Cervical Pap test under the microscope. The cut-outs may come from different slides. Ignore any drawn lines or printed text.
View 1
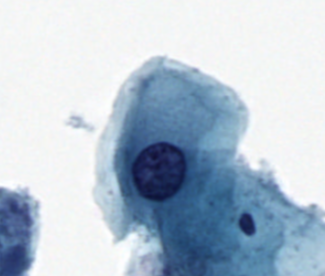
Finding: ASC-US
Category: epithelial cell abnormality, squamous
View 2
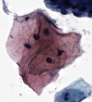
Finding: superficial squamous cell(s)
Category: normal cellular component
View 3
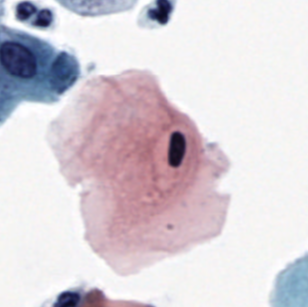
Finding: superficial squamous cell(s)
Category: normal cellular component
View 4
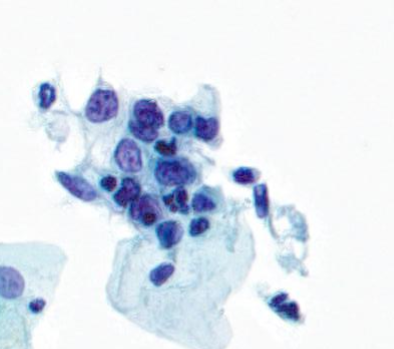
Finding: high-grade squamous intraepithelial lesion (HSIL)
Category: epithelial cell abnormality, squamous
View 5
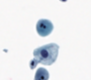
Finding: squamous metaplasia
Category: non-neoplastic finding